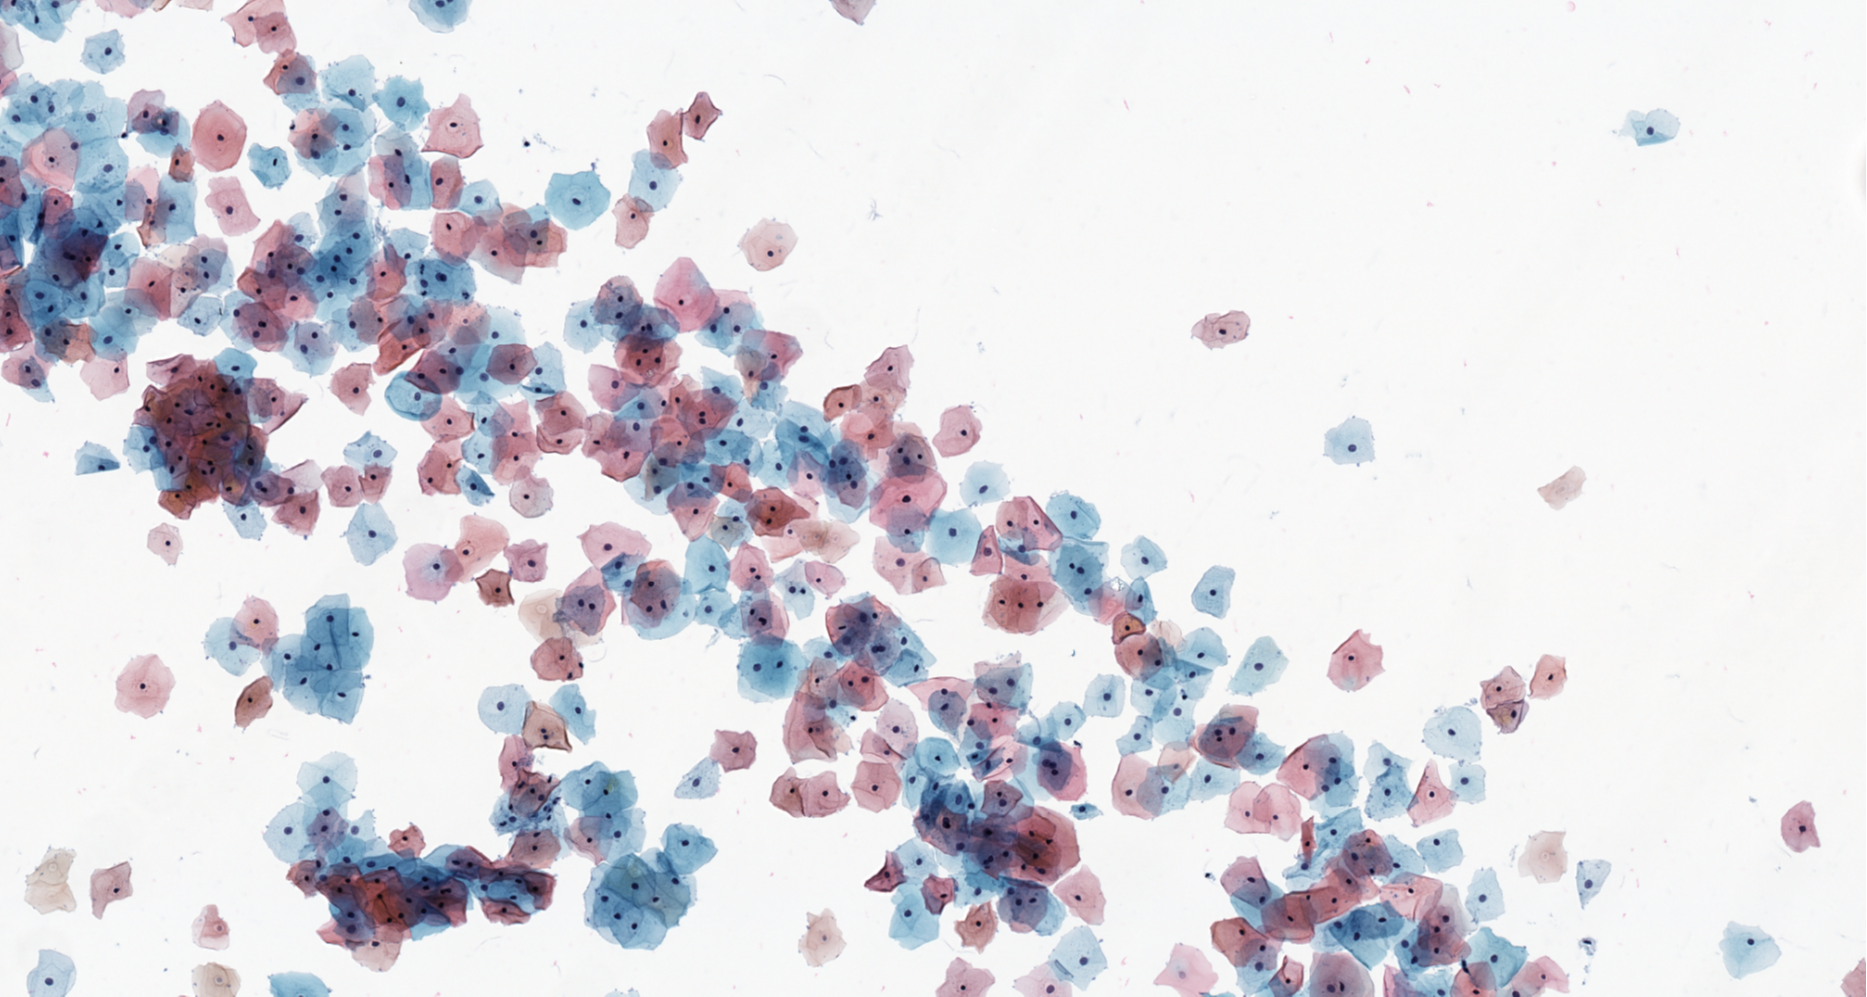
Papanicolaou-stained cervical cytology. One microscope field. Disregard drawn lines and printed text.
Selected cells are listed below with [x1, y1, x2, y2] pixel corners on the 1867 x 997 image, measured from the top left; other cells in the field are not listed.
Superficial squamous cell(s) at [103, 660, 175, 741]
Superficial squamous cell(s) at [1483, 647, 1579, 769]